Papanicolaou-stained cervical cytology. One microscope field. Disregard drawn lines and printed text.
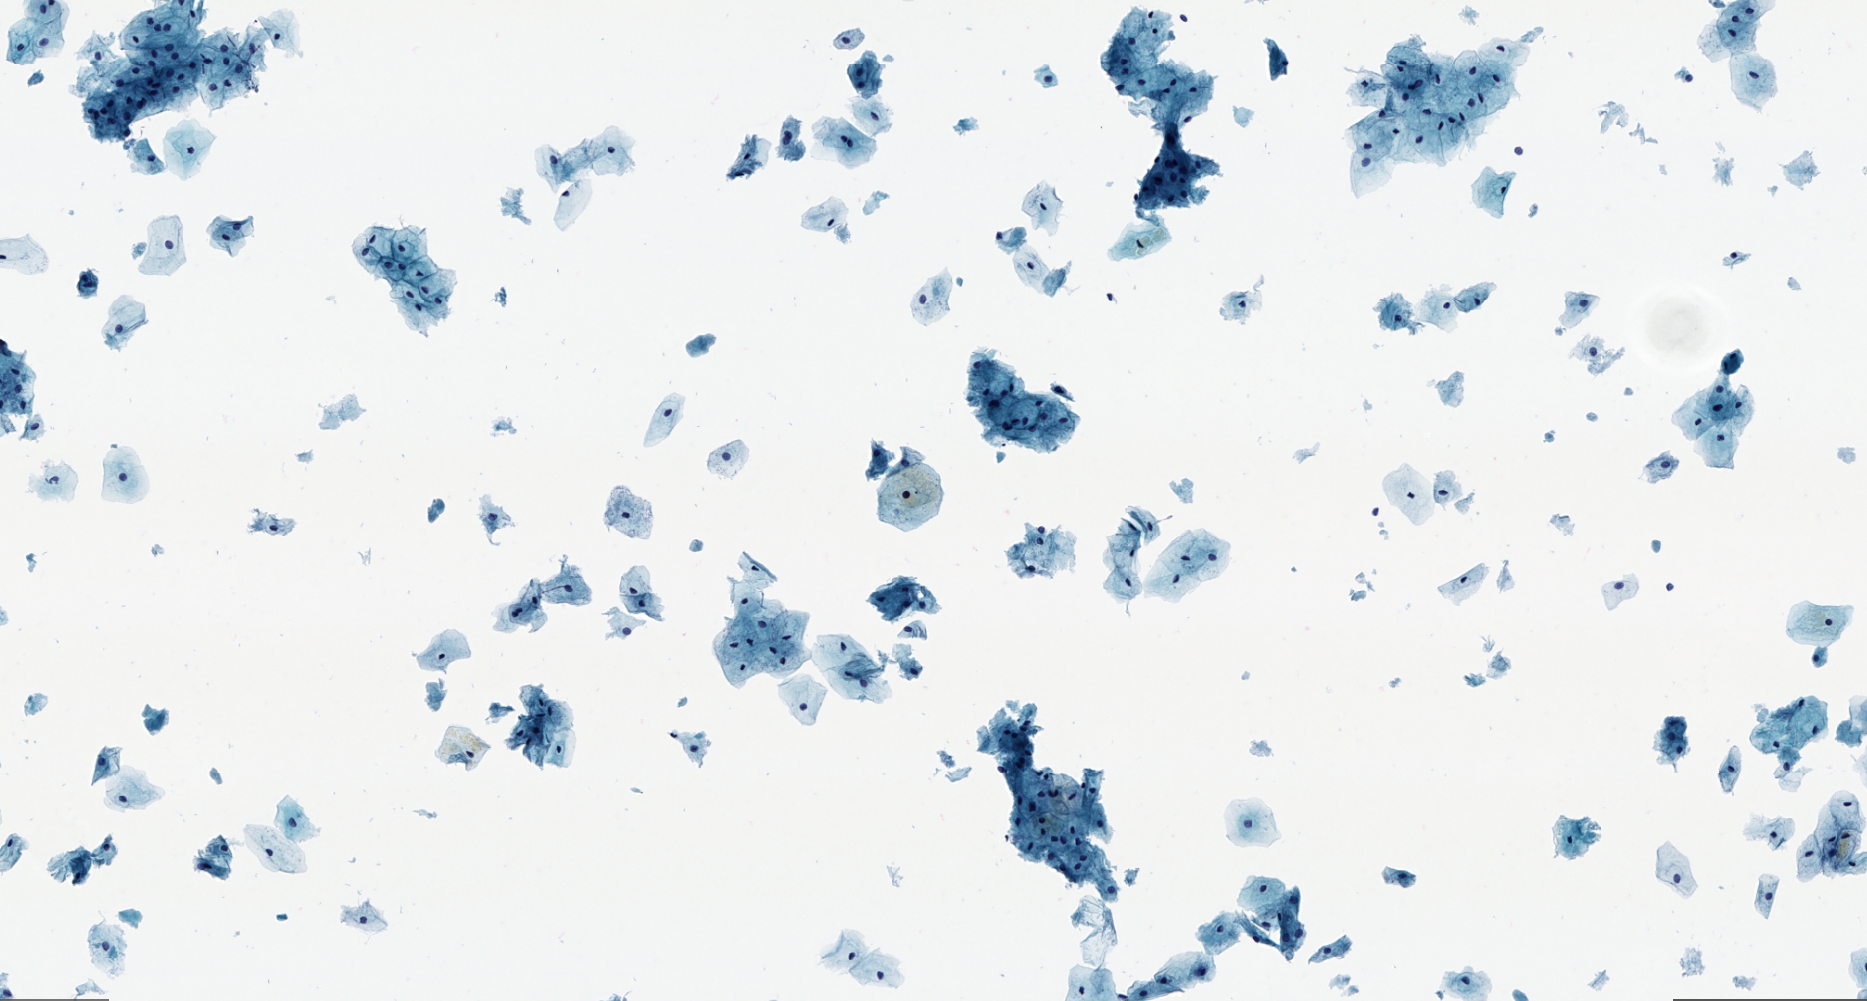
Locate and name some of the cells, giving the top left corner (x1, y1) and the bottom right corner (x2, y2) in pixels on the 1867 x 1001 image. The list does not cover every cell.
- x1=60, y1=0, x2=302, y2=157: fungal organisms morphologically consistent with Candida spp.
- x1=496, y1=556, x2=616, y2=644: fungal organisms morphologically consistent with Candida spp.
- x1=861, y1=442, x2=963, y2=543: superficial squamous cell(s)
- x1=1098, y1=478, x2=1185, y2=554: fungal organisms morphologically consistent with Candida spp.